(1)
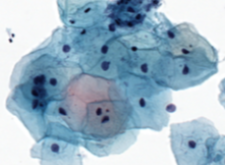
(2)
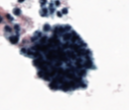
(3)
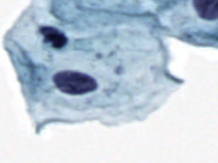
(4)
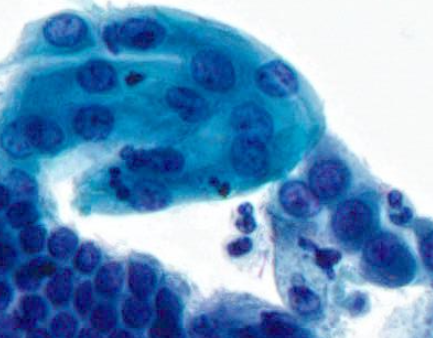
Cervical cytology, Papanicolaou stain.
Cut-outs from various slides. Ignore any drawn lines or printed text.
Image 1: intermediate squamous cell(s)
Image 2: endocervical cell(s)
Image 3: intermediate squamous cell(s)
Image 4: squamous metaplasia